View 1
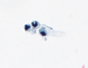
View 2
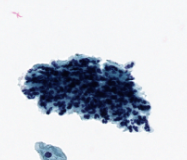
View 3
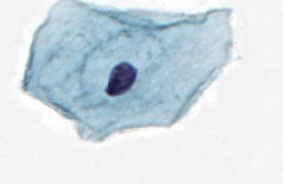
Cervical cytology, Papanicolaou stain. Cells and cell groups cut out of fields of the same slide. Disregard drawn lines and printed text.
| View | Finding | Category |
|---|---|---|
| 1 | polymorphonuclear neutrophil(s) | - |
| 2 | polymorphonuclear neutrophil(s) | - |
| 3 | intermediate squamous cell(s) | normal cellular component |